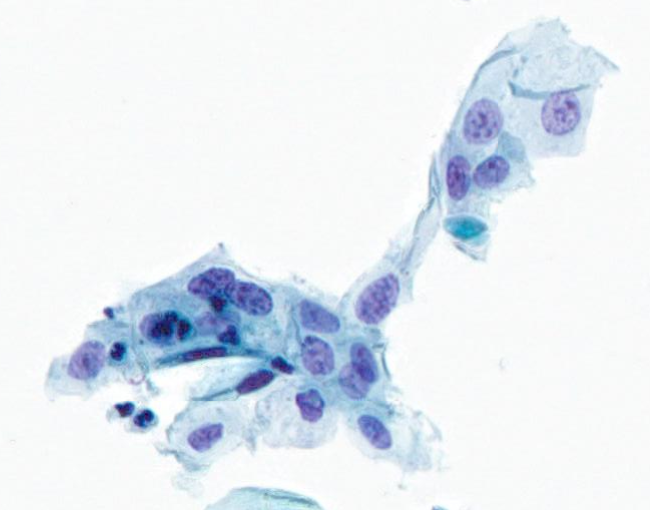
Pap test, light microscopy.
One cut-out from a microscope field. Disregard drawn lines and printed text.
Low-grade squamous intraepithelial lesion (LSIL). Category: epithelial cell abnormality, squamous.